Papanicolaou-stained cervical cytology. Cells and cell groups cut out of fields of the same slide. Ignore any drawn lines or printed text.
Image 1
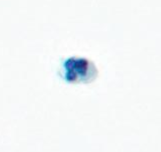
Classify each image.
Neutrophil(s).
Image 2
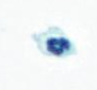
Neutrophil(s).
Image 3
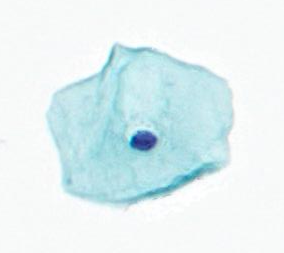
Interpretation: intermediate squamous cell(s).
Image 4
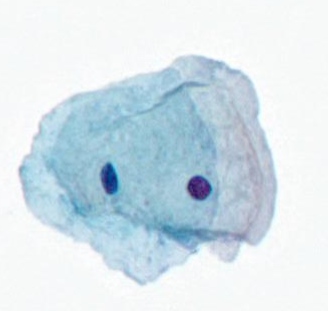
Superficial squamous cell(s).
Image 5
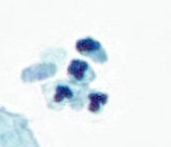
Interpretation: neutrophil(s).
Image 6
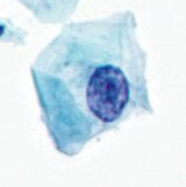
Interpretation: ASC-US.